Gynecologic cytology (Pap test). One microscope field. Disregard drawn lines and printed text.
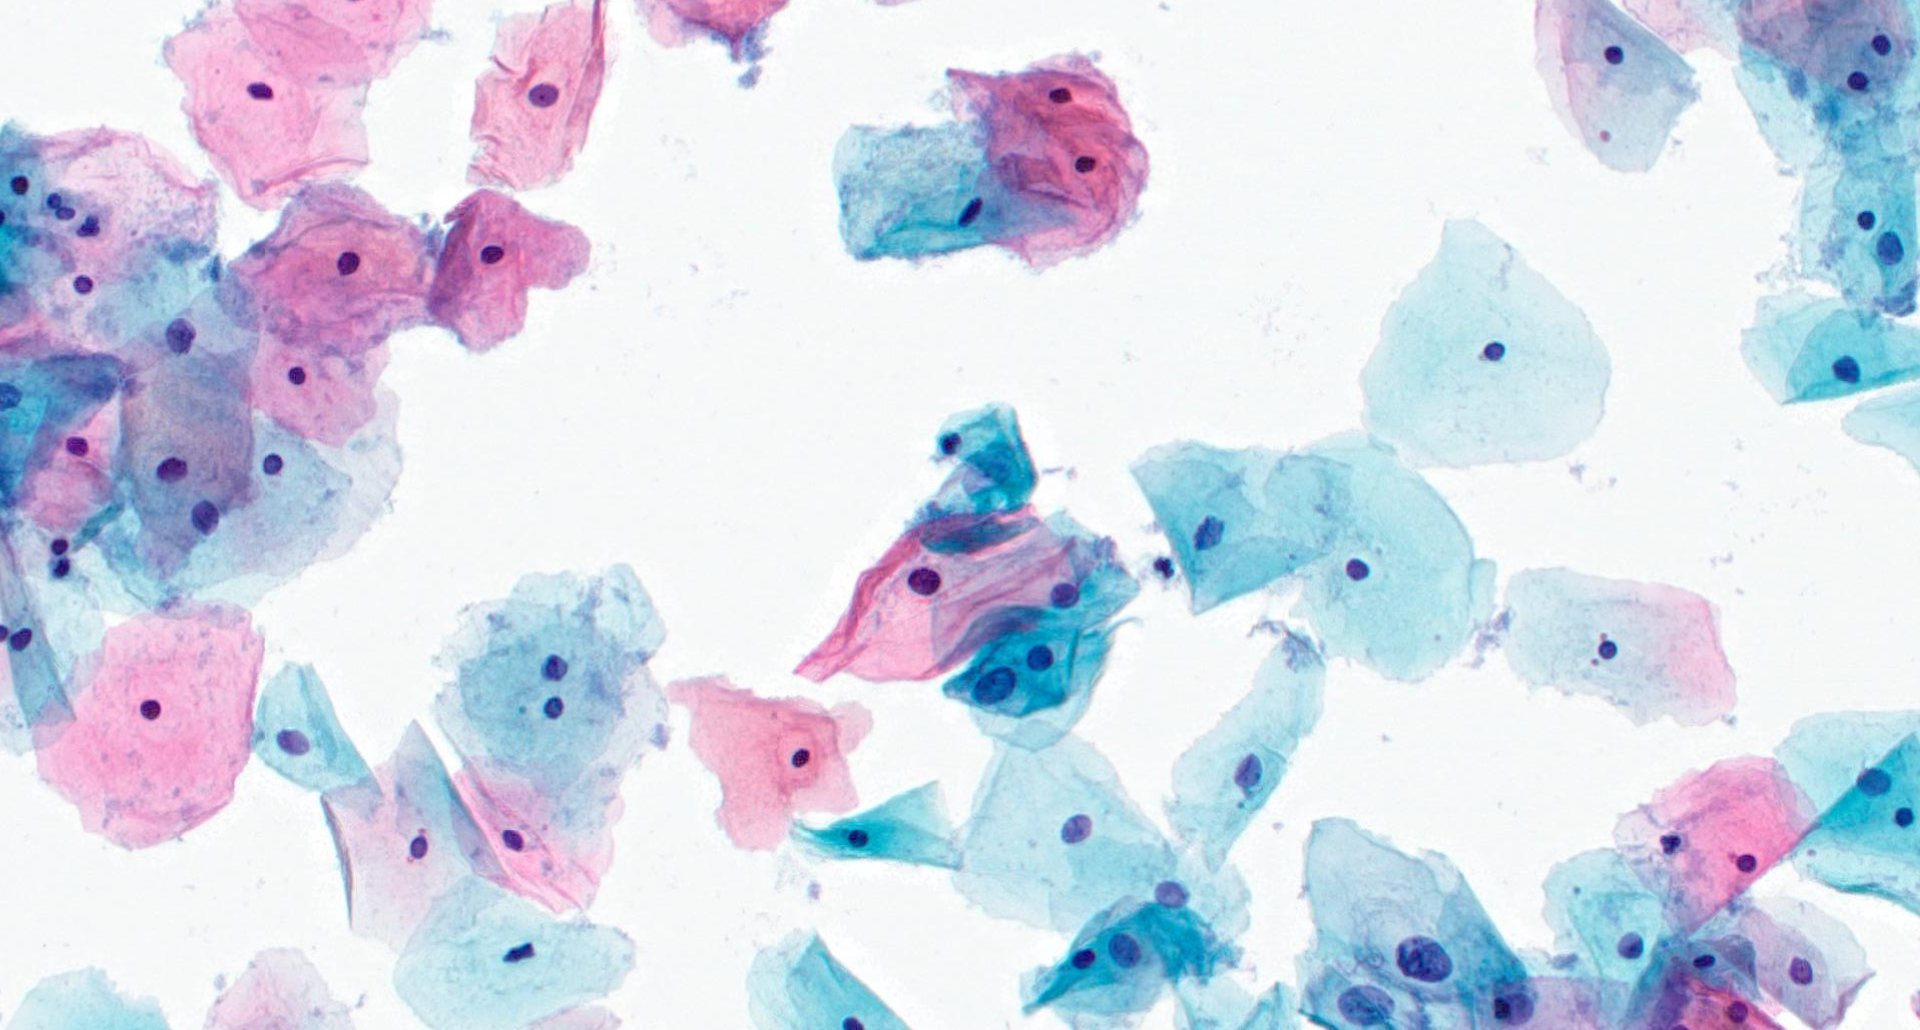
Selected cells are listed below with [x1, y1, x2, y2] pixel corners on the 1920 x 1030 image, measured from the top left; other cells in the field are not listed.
- [210, 182, 598, 354]: superficial squamous cell(s)
- [221, 661, 422, 832]: intermediate squamous cell(s)
- [803, 36, 1157, 281]: superficial squamous cell(s)
- [1261, 791, 1527, 1022]: atypical squamous cells of undetermined significance (ASC-US)
- [1342, 189, 1633, 478]: superficial squamous cell(s)
- [1498, 543, 1753, 737]: superficial squamous cell(s)